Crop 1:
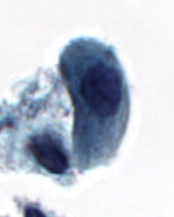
Cervical Pap test under the microscope.
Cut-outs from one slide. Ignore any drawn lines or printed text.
Seen here: squamous metaplasia (category: non-neoplastic finding).
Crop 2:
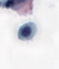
Seen here: squamous metaplasia (category: non-neoplastic finding).
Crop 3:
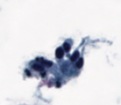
Endocervical glandular cell(s).
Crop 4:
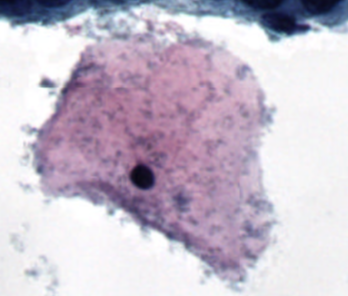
Seen here: superficial squamous cell(s) (category: normal cellular component).
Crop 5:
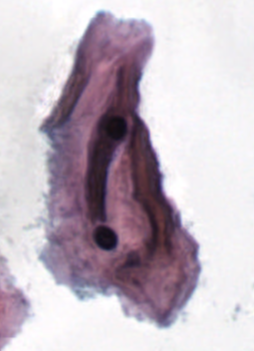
The finding here is superficial squamous cell(s).